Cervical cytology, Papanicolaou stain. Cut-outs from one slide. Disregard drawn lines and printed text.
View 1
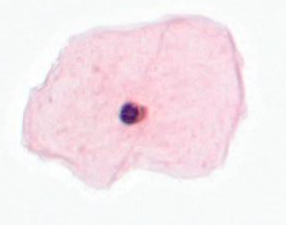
{"finding": "superficial squamous cell(s)", "category": "normal cellular component"}
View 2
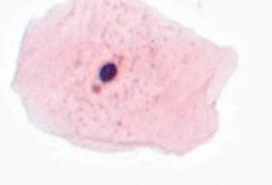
{"finding": "superficial squamous cell(s)", "category": "normal cellular component"}
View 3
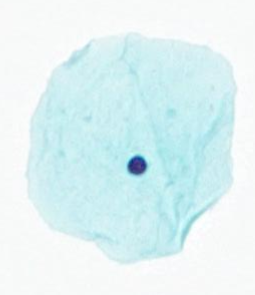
{"finding": "superficial squamous cell(s)", "category": "normal cellular component"}